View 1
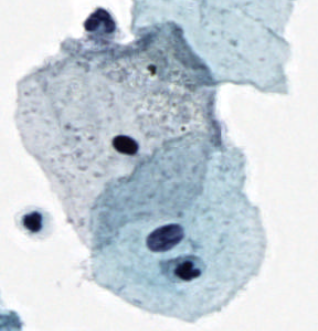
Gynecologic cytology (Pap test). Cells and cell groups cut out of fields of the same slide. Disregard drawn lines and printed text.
{"finding": "intermediate squamous cell(s)", "category": "normal cellular component"}
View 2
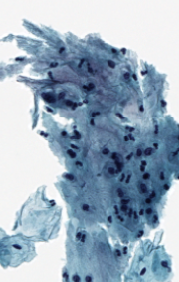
{"finding": "intermediate squamous cell(s)", "category": "normal cellular component"}
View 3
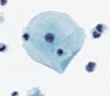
{"finding": "intermediate squamous cell(s)", "category": "normal cellular component"}